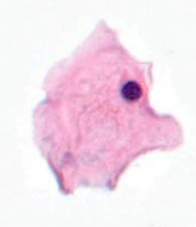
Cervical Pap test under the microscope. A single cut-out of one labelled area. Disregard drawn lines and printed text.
This shows superficial squamous cell(s).